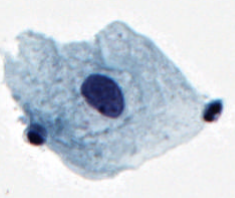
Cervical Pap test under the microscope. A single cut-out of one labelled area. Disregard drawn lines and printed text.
Interpretation: intermediate squamous cell(s).